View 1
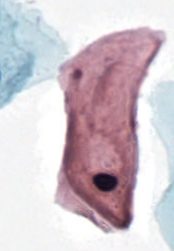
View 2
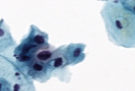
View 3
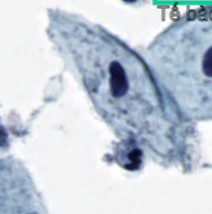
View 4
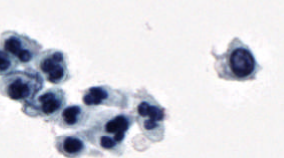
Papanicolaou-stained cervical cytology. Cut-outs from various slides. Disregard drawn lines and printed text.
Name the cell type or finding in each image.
View 1: superficial squamous cell(s)
View 2: atypical squamous cells, cannot exclude HSIL (ASC-H)
View 3: superficial squamous cell(s)
View 4: neutrophil(s)